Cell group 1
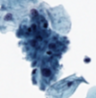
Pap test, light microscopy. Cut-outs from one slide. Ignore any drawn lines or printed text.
Finding: Trichomonas vaginalis
Category: organism
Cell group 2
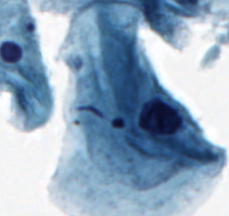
Finding: intermediate squamous cell(s)
Category: normal cellular component
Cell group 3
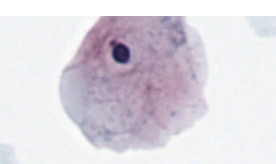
Finding: superficial squamous cell(s)
Category: normal cellular component